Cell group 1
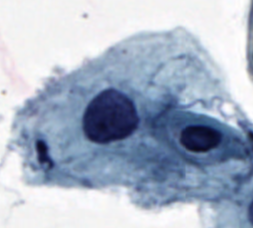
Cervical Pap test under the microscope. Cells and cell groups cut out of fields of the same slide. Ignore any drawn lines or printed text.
Gardnerella vaginalis. Category: organism.
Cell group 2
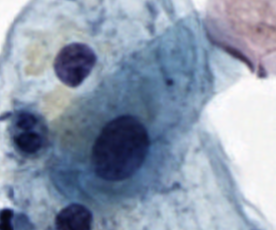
Interpretation: intermediate squamous cell(s).